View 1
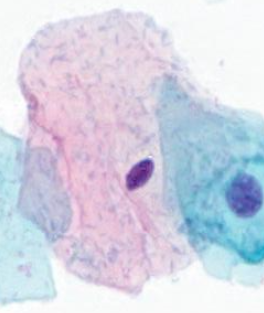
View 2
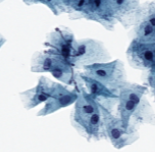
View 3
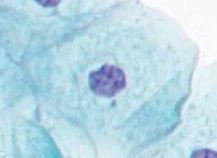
Cervical cytology, Papanicolaou stain.
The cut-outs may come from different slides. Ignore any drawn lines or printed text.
{"view_1": "superficial squamous cell(s)", "view_2": "Candida spp.", "view_3": "intermediate squamous cell(s)"}